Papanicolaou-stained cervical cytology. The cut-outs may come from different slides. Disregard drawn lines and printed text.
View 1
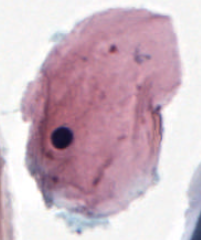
Finding: superficial squamous cell(s)
Category: normal cellular component
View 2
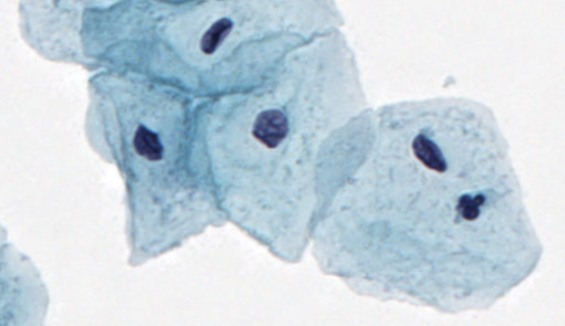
Finding: intermediate squamous cell(s)
Category: normal cellular component
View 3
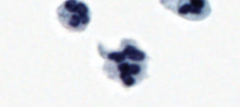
Finding: neutrophil(s)
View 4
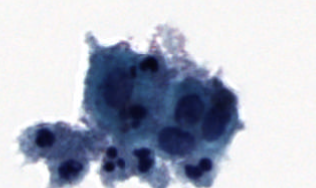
Finding: parabasal cell(s)
Category: normal cellular component